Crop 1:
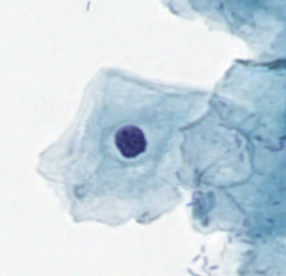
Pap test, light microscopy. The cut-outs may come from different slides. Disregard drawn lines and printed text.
Read as intermediate squamous cell(s).
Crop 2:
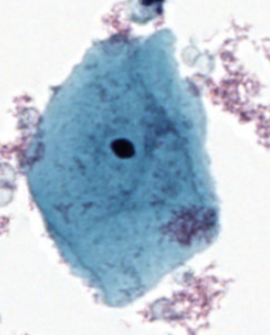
Seen here: superficial squamous cell(s) (category: normal cellular component).
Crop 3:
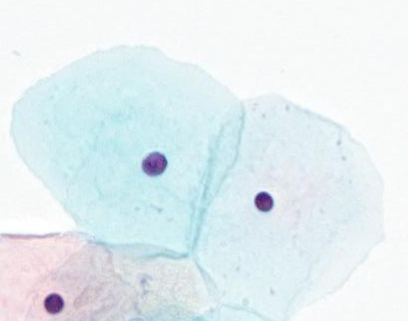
Interpretation: superficial squamous cell(s).
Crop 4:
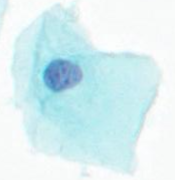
This shows intermediate squamous cell(s).
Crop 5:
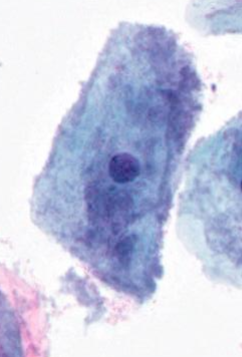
Read as Gardnerella vaginalis (shift in flora suggestive of bacterial vaginosis).